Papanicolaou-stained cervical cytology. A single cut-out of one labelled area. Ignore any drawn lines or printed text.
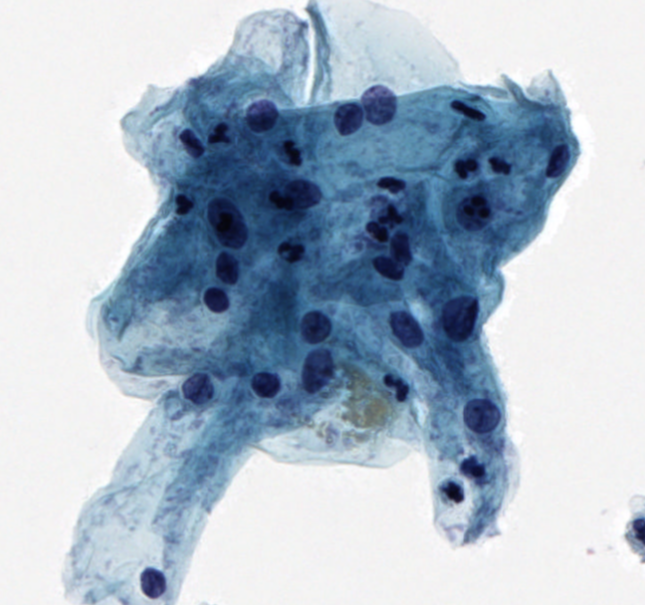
Finding: intermediate squamous cell(s)
Category: normal cellular component